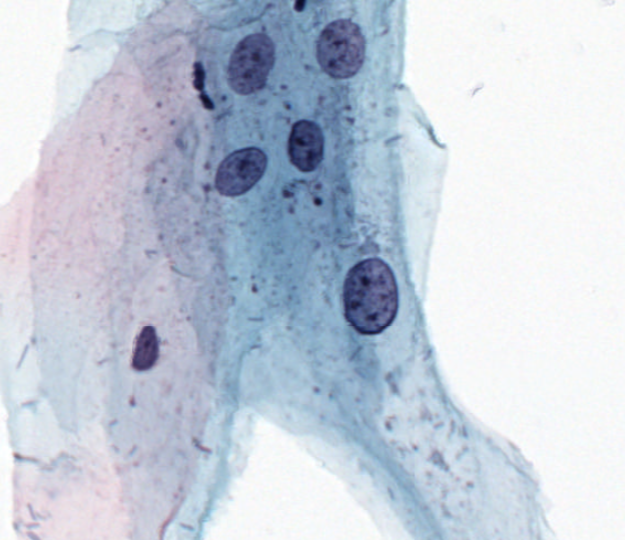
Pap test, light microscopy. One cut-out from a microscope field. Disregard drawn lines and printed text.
{"finding": "intermediate squamous cell(s)", "category": "normal cellular component"}